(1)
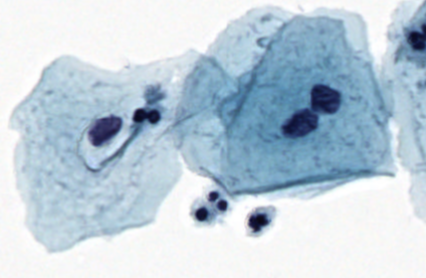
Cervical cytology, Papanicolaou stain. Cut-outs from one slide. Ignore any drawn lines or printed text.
Finding: intermediate squamous cell(s)
Category: normal cellular component
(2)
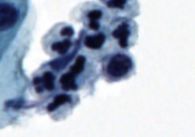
Finding: polymorphonuclear neutrophil(s)
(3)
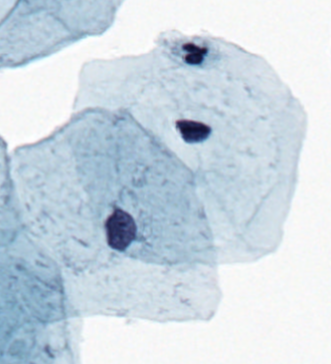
Finding: intermediate squamous cell(s)
Category: normal cellular component
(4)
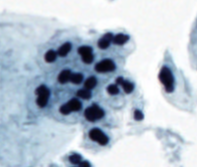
Finding: polymorphonuclear neutrophil(s)
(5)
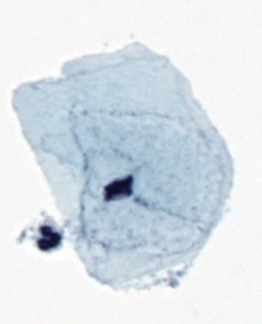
Finding: superficial squamous cell(s)
Category: normal cellular component
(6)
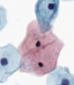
Finding: superficial squamous cell(s)
Category: normal cellular component